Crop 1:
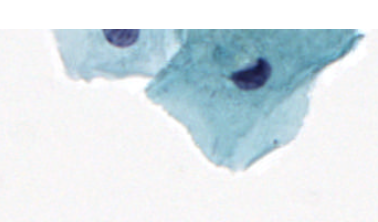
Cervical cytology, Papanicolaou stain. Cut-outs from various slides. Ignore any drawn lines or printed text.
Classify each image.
Intermediate squamous cell(s). Category: normal cellular component.
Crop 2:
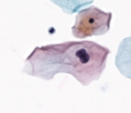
Atypical squamous cells of undetermined significance (ASC-US).
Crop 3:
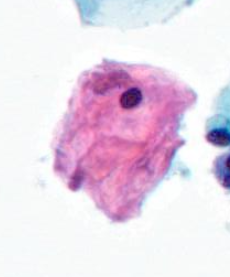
Seen here: superficial squamous cell(s) (category: normal cellular component).
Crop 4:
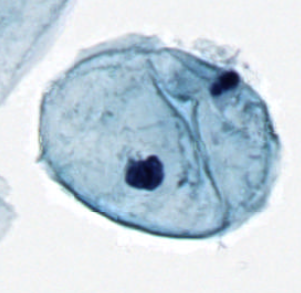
Interpretation: intermediate squamous cell(s).
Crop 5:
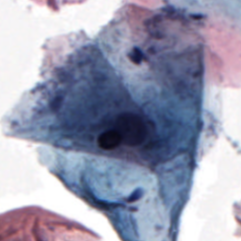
This shows superficial squamous cell(s).
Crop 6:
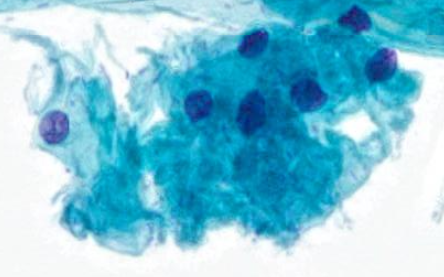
Intermediate squamous cell(s). Category: normal cellular component.